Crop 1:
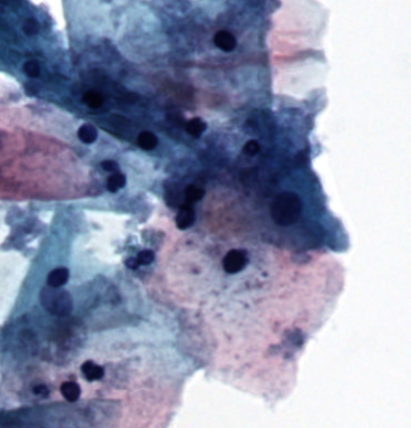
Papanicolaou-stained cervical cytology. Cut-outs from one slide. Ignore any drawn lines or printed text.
Finding: Gardnerella vaginalis
Category: organism
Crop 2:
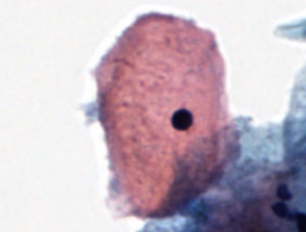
Finding: superficial squamous cell(s)
Category: normal cellular component
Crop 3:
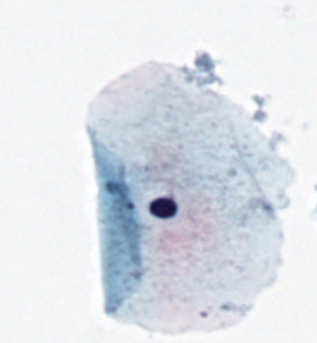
Finding: superficial squamous cell(s)
Category: normal cellular component
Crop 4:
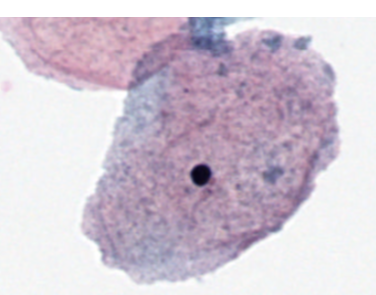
Finding: Gardnerella vaginalis
Category: organism
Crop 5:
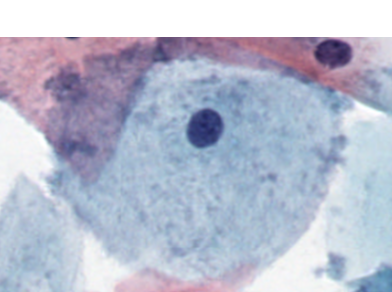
Finding: intermediate squamous cell(s)
Category: normal cellular component
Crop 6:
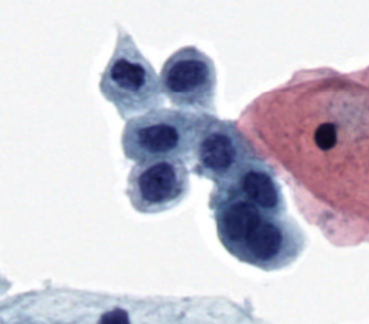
Finding: ASC-US
Category: epithelial cell abnormality, squamous